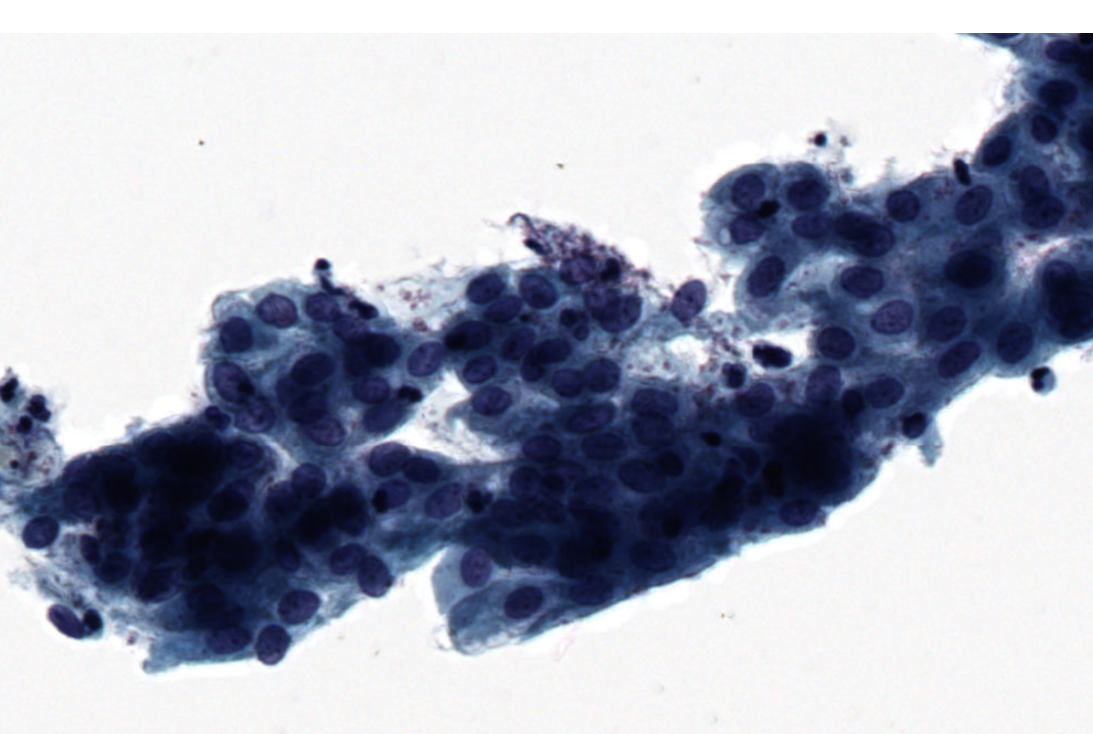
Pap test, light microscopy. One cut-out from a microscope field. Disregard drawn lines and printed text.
Seen here: endocervical glandular cell(s) (category: normal cellular component).